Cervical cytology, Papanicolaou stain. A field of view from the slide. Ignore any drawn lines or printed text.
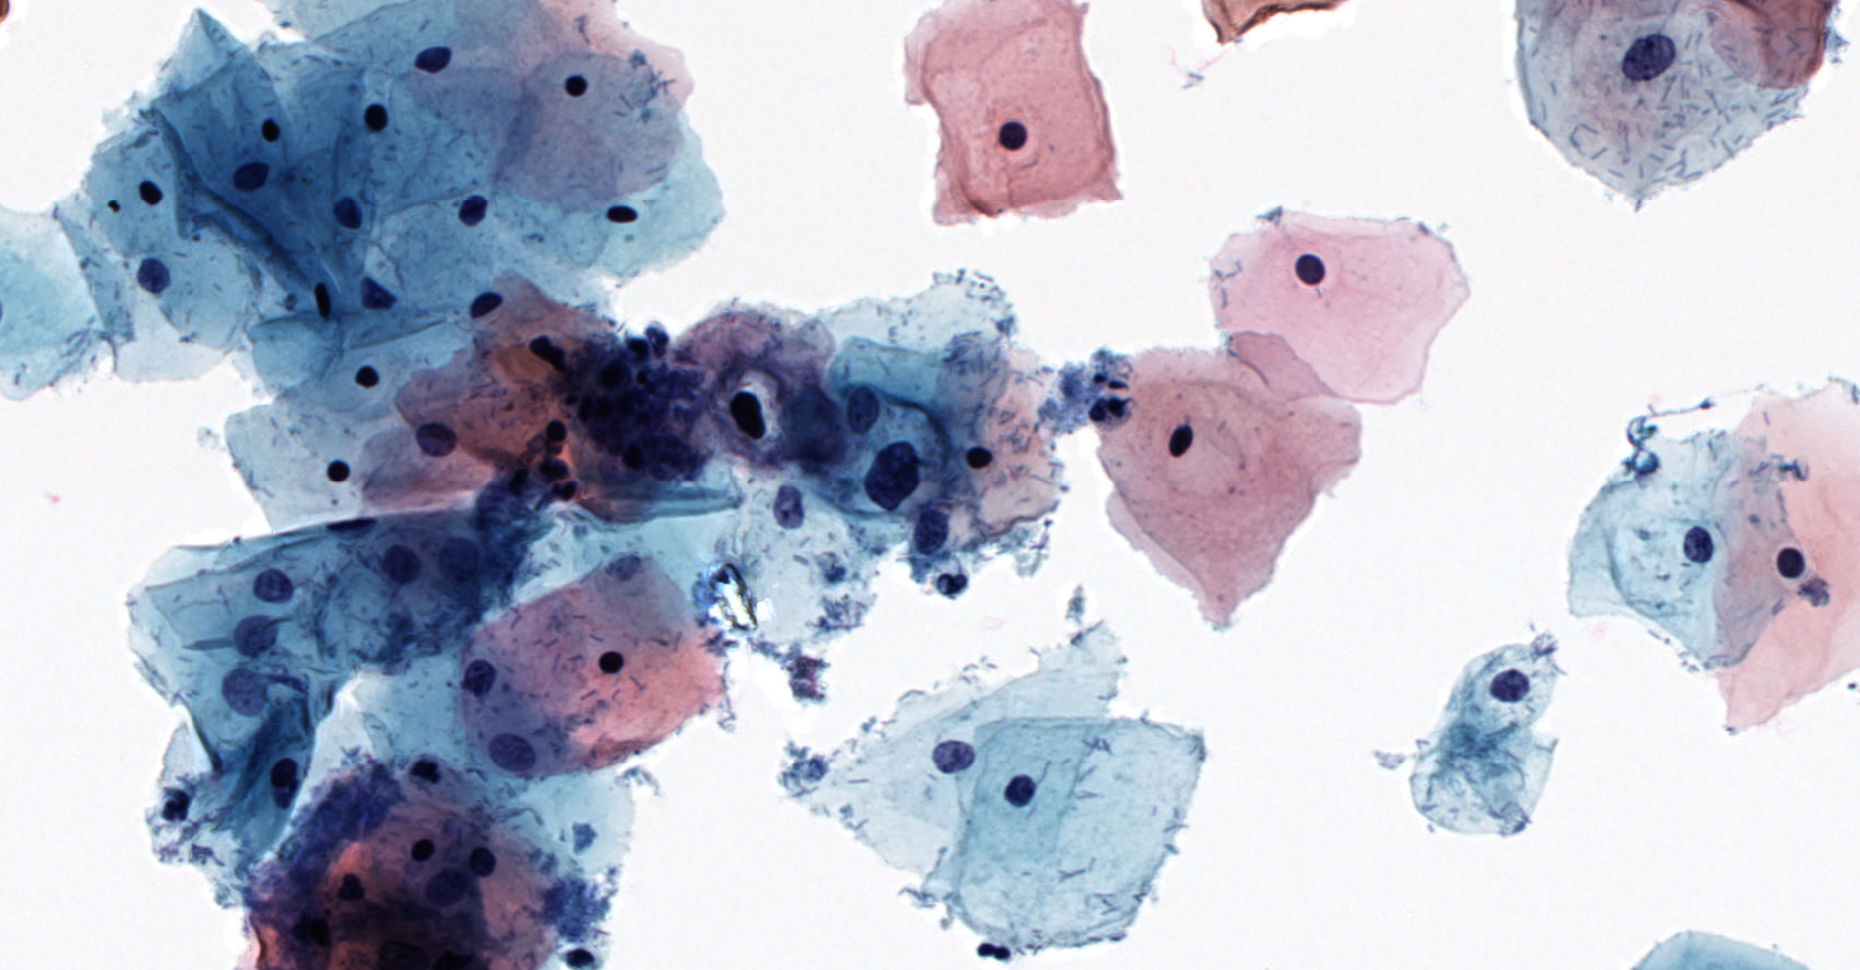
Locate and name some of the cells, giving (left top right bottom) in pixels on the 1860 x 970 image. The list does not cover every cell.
1. Intermediate squamous cell(s): (20 5 581 351)
2. Intermediate squamous cell(s): (815 683 1287 970)
3. Superficial squamous cell(s): (878 0 1152 235)
4. Superficial squamous cell(s): (1198 195 1469 462)
5. Intermediate squamous cell(s): (1410 425 1786 949)
6. Intermediate squamous cell(s): (1475 0 1860 222)